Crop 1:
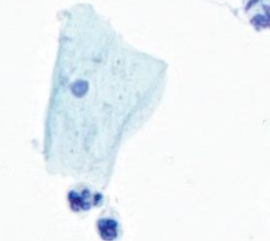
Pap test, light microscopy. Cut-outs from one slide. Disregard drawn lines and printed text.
Interpretation: intermediate squamous cell(s).
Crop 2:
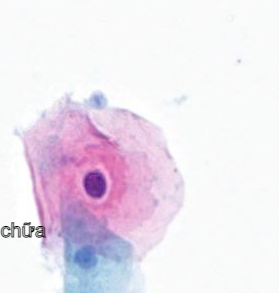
Squamous cell(s) with a perinuclear halo.